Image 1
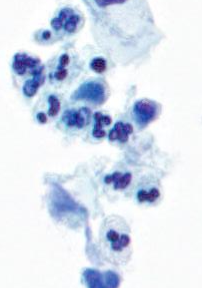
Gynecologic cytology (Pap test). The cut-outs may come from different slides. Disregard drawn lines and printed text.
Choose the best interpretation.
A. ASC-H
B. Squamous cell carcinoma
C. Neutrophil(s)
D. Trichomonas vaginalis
C. Neutrophil(s)
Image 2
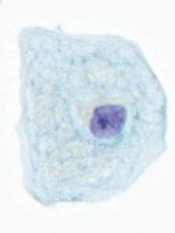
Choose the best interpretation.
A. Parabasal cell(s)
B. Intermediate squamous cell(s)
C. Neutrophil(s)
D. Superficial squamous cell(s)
B. Intermediate squamous cell(s)